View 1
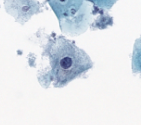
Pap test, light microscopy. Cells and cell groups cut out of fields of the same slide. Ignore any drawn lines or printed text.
Seen here: ASC-US (category: epithelial cell abnormality, squamous).
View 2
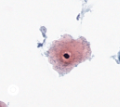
The finding here is squamous cell(s) with a perinuclear halo.
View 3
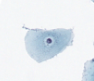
This shows squamous cell(s) with a perinuclear halo.
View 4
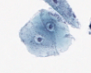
The finding here is squamous cell(s) with a perinuclear halo.
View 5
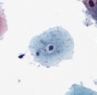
Read as squamous cell(s) with a perinuclear halo.